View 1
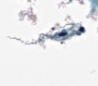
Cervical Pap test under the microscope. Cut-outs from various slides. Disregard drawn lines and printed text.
Fungal organisms morphologically consistent with Candida spp.
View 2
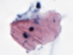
Interpretation: superficial squamous cell(s).
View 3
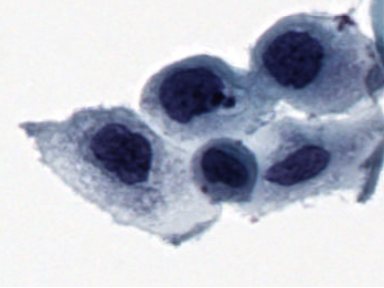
Interpretation: HSIL.
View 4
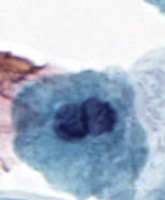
Seen here: ASC-US (category: epithelial cell abnormality, squamous).